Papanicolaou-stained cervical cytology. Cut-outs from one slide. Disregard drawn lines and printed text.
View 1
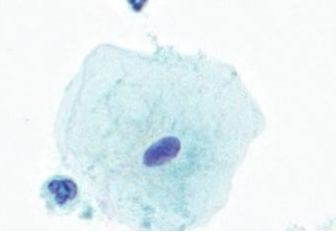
Intermediate squamous cell(s).
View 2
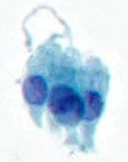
This shows endocervical glandular cell(s).
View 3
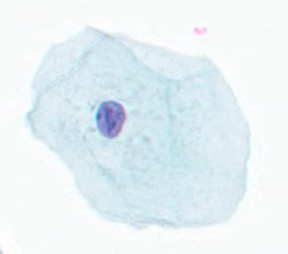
Read as intermediate squamous cell(s).
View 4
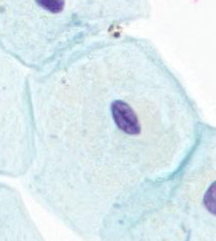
This shows intermediate squamous cell(s).
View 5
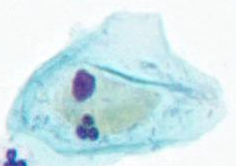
The finding here is intermediate squamous cell(s).